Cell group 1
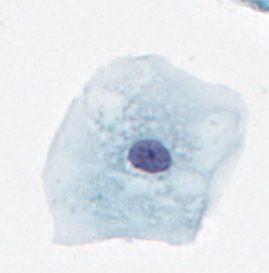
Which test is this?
Pap test, light microscopy.
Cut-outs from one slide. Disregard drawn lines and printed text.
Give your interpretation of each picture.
Read as intermediate squamous cell(s).
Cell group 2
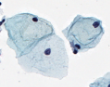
Read as superficial squamous cell(s).
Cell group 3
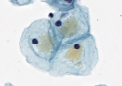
This shows superficial squamous cell(s).